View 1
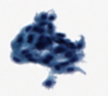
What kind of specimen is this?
Gynecologic cytology (Pap test).
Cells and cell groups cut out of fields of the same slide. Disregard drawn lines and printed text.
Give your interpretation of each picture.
Interpretation: squamous metaplasia.
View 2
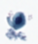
Squamous metaplasia. Category: non-neoplastic finding.